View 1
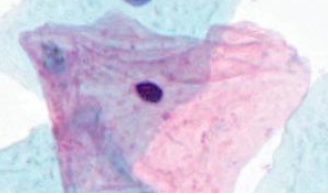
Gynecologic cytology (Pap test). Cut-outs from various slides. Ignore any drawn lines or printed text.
Interpretation: superficial squamous cell(s).
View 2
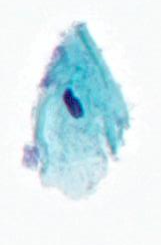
Seen here: intermediate squamous cell(s) (category: normal cellular component).
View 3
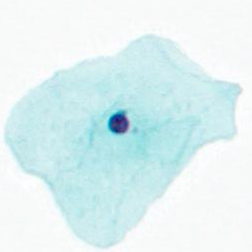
The finding here is superficial squamous cell(s).
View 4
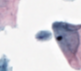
Trichomonas vaginalis.
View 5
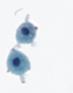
Read as parabasal cell(s).
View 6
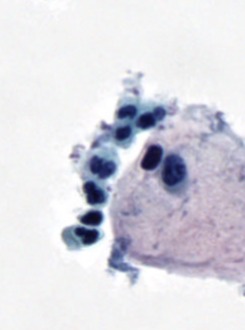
Read as intermediate squamous cell(s).
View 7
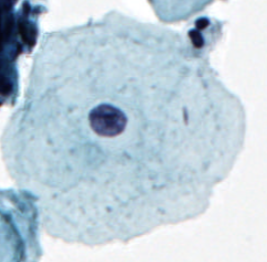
The finding here is intermediate squamous cell(s).
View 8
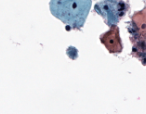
Seen here: Trichomonas vaginalis (category: organism).